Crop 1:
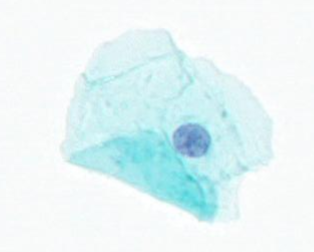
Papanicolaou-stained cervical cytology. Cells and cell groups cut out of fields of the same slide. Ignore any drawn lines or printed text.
The finding here is intermediate squamous cell(s).
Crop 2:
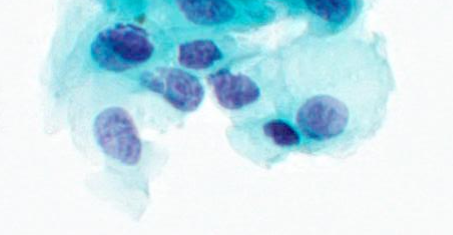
Low-grade squamous intraepithelial lesion (LSIL). Category: epithelial cell abnormality, squamous.
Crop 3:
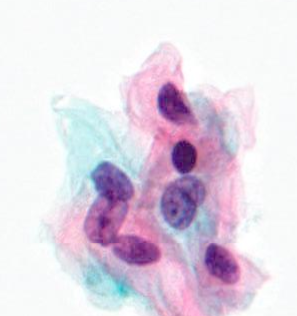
ASC-H.